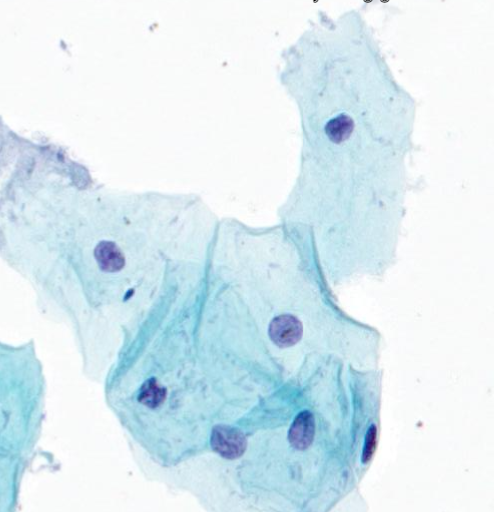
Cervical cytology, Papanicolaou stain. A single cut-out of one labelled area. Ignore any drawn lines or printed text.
Interpretation: intermediate squamous cell(s).